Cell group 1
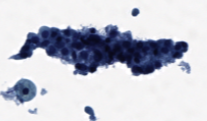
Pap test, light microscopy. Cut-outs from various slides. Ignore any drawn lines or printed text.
This shows parabasal cell(s).
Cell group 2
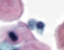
This shows Trichomonas vaginalis.
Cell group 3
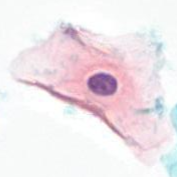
This shows keratotic change.
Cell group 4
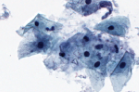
Seen here: Gardnerella vaginalis (category: organism).
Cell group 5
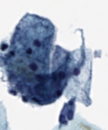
The finding here is Gardnerella vaginalis.